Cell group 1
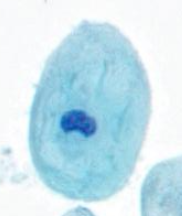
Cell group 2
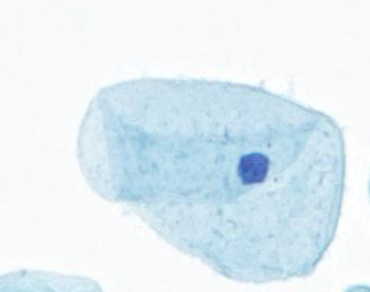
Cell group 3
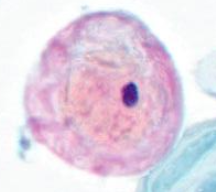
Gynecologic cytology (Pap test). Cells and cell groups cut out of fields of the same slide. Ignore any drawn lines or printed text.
{"cell_group_1": "intermediate squamous cell(s)", "cell_group_2": "intermediate squamous cell(s)", "cell_group_3": "superficial squamous cell(s)"}